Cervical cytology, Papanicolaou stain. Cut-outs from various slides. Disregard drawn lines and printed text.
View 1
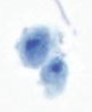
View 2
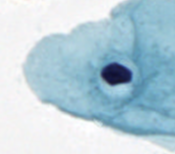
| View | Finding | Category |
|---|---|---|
| 1 | Trichomonas vaginalis | organism |
| 2 | superficial squamous cell(s) | normal cellular component |